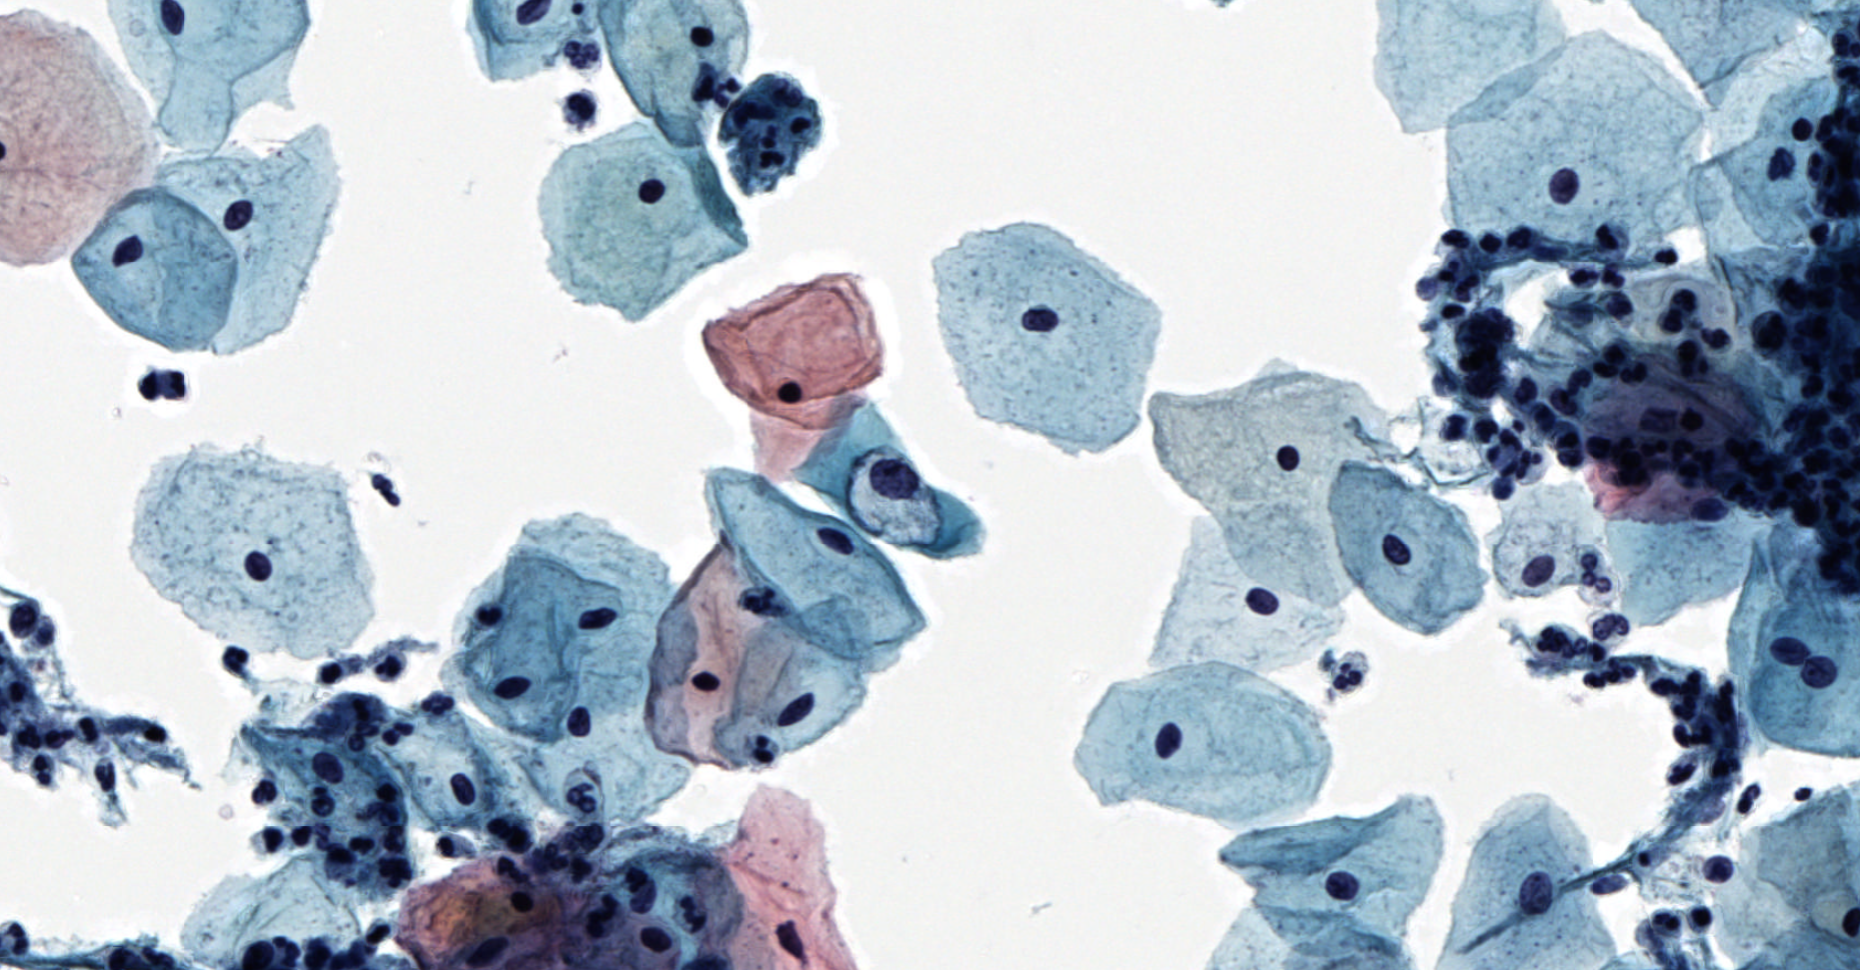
Pap test, light microscopy.
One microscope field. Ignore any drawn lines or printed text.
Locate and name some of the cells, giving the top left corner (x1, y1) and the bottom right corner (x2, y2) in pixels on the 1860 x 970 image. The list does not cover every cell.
LSIL at x1=795, y1=403, x2=1032, y2=585
Intermediate squamous cell(s) at x1=916, y1=211, x2=1134, y2=439